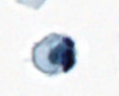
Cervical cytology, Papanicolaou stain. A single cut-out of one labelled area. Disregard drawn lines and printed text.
{"finding": "neutrophil(s)"}